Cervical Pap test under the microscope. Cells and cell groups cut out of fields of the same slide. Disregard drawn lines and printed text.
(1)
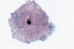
Seen here: shift in flora suggestive of bacterial vaginosis (category: organism).
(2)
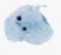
Seen here: superficial squamous cell(s) (category: normal cellular component).
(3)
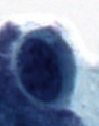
HSIL. Category: epithelial cell abnormality, squamous.
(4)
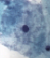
Seen here: shift in flora suggestive of bacterial vaginosis (category: organism).
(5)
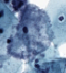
Interpretation: shift in flora suggestive of bacterial vaginosis.
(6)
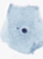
Intermediate squamous cell(s).